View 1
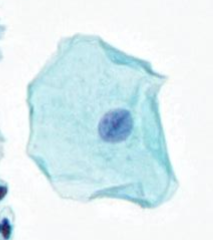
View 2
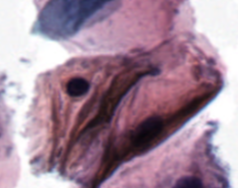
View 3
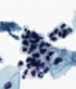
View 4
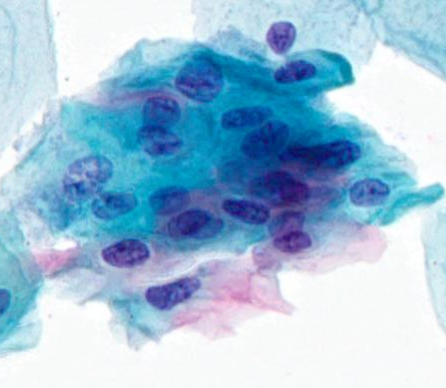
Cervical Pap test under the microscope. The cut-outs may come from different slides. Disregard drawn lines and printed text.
View 1: intermediate squamous cell(s)
View 2: superficial squamous cell(s)
View 3: polymorphonuclear neutrophil(s)
View 4: atypical squamous cells of undetermined significance (ASC-US)